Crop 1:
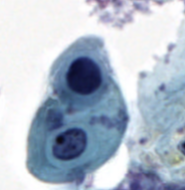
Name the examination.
Cervical cytology, Papanicolaou stain.
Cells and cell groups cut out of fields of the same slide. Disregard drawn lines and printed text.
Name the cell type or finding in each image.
Atypical squamous cells, cannot exclude HSIL (ASC-H). Category: epithelial cell abnormality, squamous.
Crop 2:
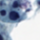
This shows high-grade squamous intraepithelial lesion (HSIL).
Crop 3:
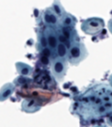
Read as atypical squamous cells, cannot exclude HSIL (ASC-H).
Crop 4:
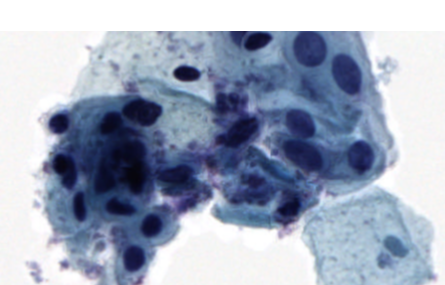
This shows atypical squamous cells, cannot exclude HSIL (ASC-H).
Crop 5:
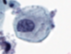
Atypical squamous cells, cannot exclude HSIL (ASC-H).
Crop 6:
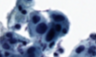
The finding here is high-grade squamous intraepithelial lesion (HSIL).